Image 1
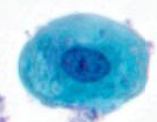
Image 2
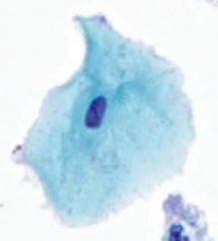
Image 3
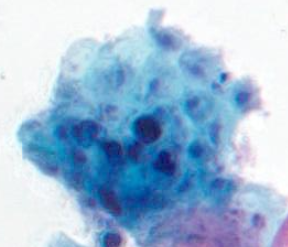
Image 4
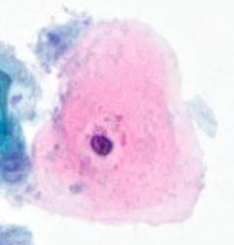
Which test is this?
Cervical Pap test under the microscope.
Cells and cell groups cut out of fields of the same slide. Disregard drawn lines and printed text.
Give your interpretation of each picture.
Image 1: atypical squamous cells, cannot exclude HSIL (ASC-H)
Image 2: superficial squamous cell(s)
Image 3: Trichomonas vaginalis
Image 4: superficial squamous cell(s)